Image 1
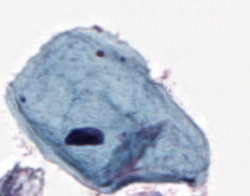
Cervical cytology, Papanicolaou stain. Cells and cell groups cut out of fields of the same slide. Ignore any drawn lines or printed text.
The finding here is intermediate squamous cell(s).
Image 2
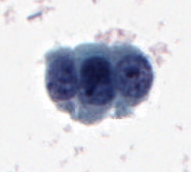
Read as endocervical glandular cell(s).